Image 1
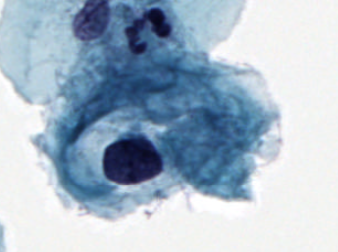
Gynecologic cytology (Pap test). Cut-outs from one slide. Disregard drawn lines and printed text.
Finding: low-grade squamous intraepithelial lesion (LSIL)
Category: epithelial cell abnormality, squamous
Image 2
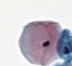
Finding: superficial squamous cell(s)
Category: normal cellular component
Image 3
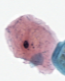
Finding: superficial squamous cell(s)
Category: normal cellular component